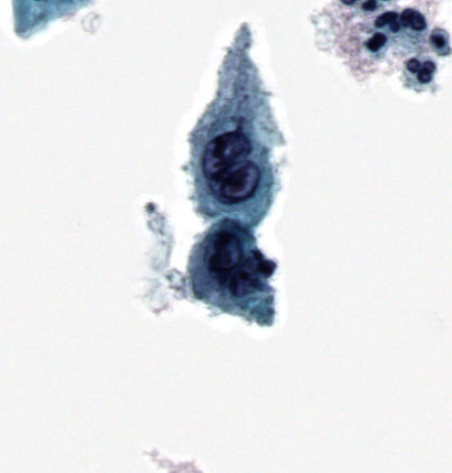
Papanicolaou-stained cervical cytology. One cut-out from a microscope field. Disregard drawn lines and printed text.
{"finding": "HSV-infected cell(s)", "category": "organism"}